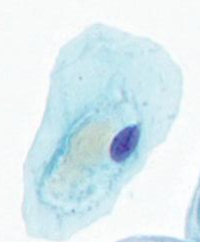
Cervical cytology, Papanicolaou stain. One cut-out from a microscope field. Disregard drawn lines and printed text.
Finding: intermediate squamous cell(s)
Category: normal cellular component